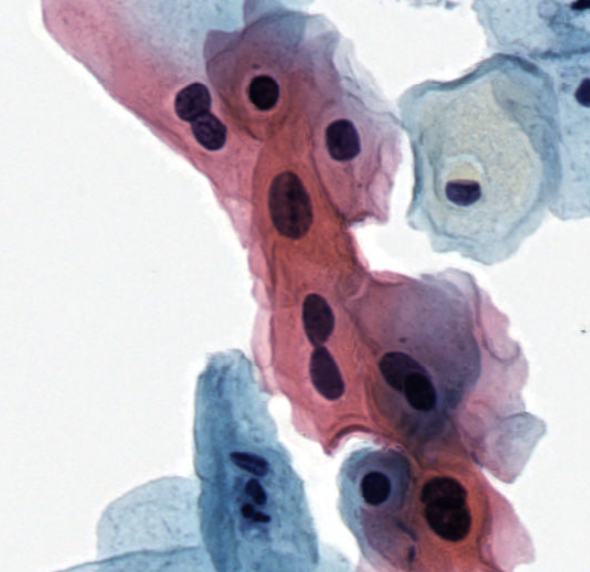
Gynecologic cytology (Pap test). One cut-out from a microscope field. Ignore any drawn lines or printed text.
This shows atypical squamous cells of undetermined significance (ASC-US).